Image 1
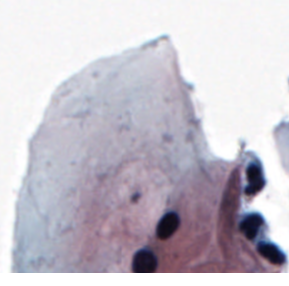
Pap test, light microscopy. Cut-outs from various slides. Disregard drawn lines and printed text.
Superficial squamous cell(s).
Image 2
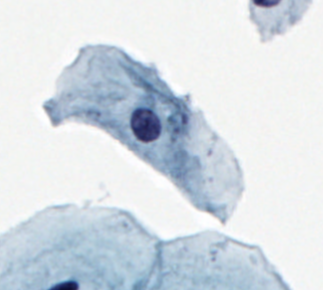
Seen here: intermediate squamous cell(s) (category: normal cellular component).
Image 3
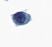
Seen here: parabasal cell(s) (category: normal cellular component).
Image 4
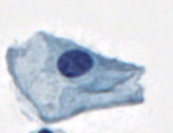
This shows intermediate squamous cell(s).
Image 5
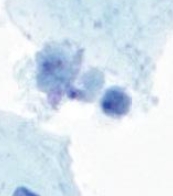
Seen here: Trichomonas vaginalis (category: organism).